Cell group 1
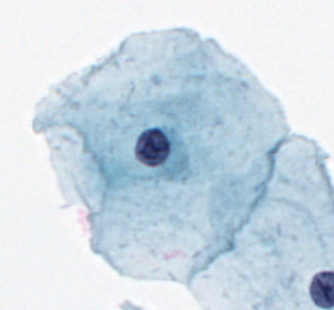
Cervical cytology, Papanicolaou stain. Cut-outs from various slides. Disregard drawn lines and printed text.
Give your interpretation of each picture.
Interpretation: intermediate squamous cell(s).
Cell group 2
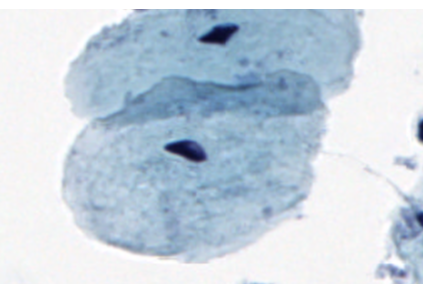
Superficial squamous cell(s). Category: normal cellular component.
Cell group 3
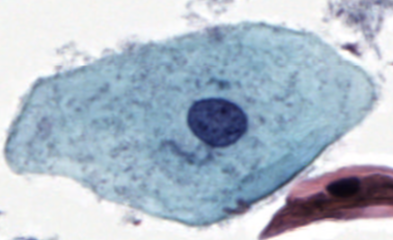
Interpretation: intermediate squamous cell(s).